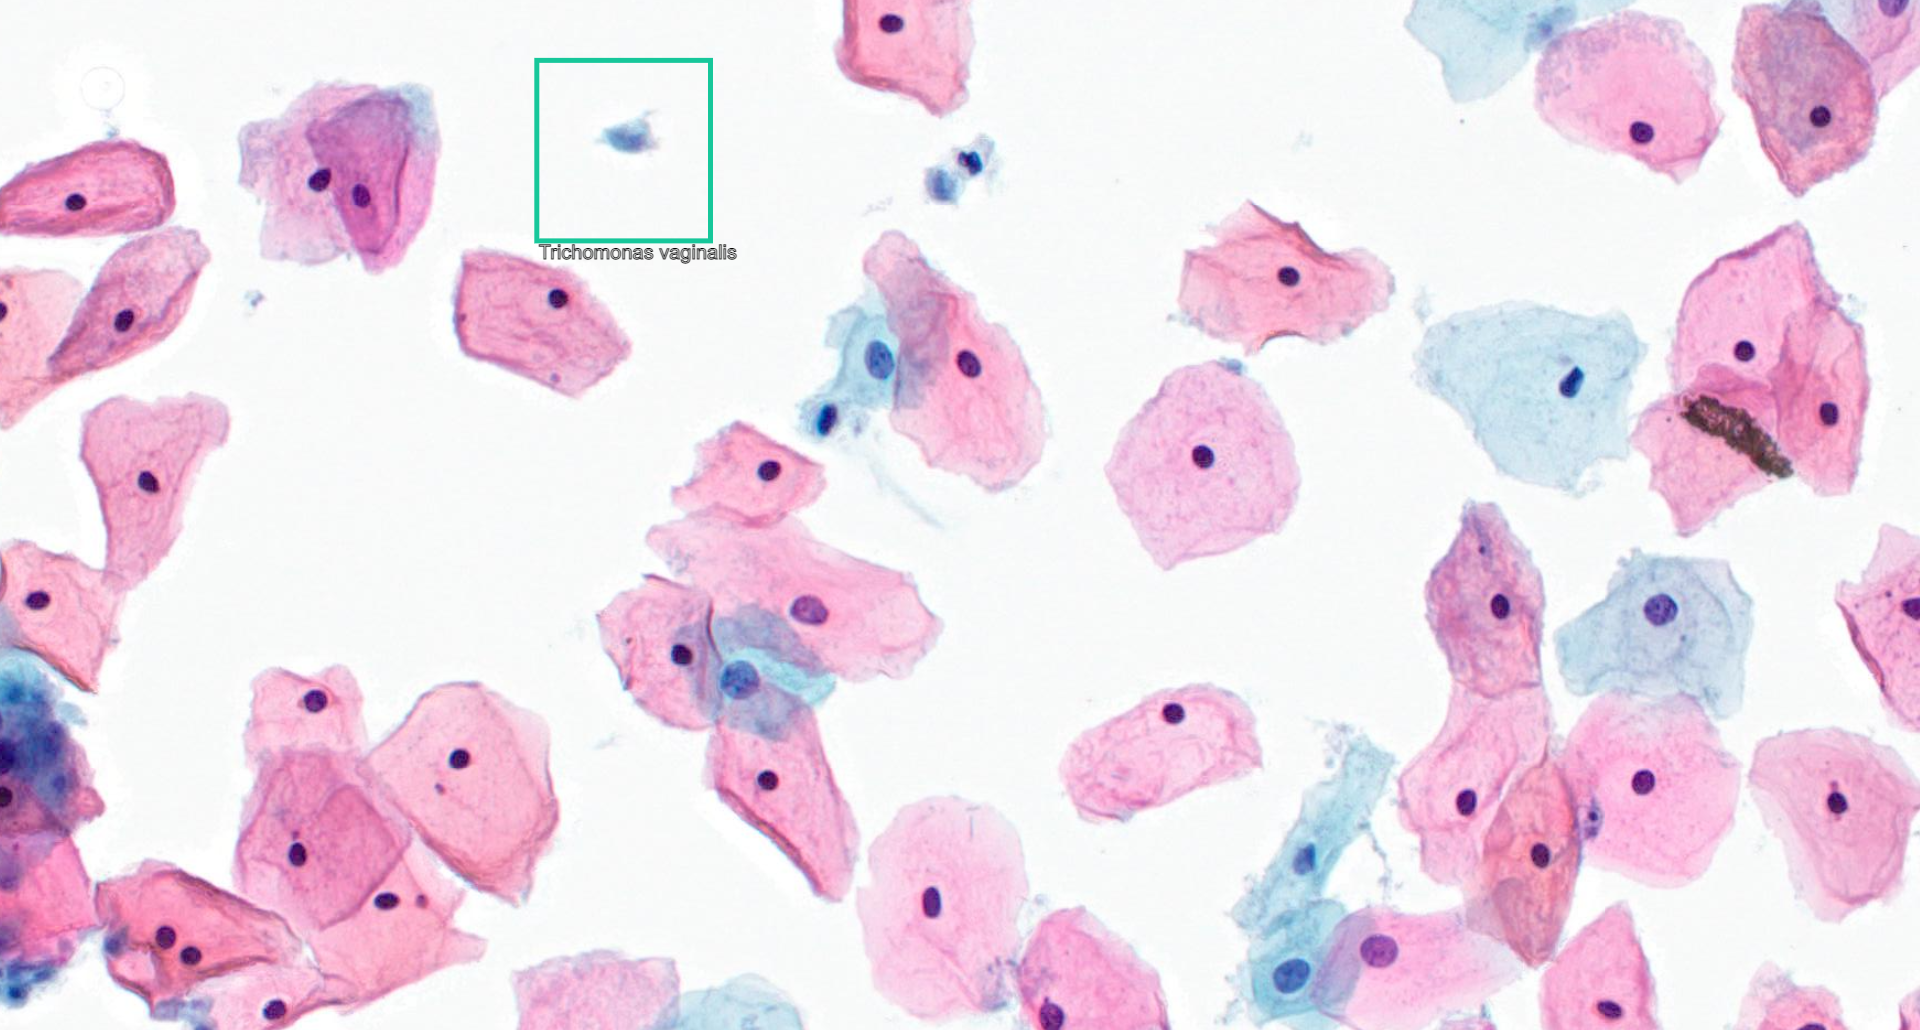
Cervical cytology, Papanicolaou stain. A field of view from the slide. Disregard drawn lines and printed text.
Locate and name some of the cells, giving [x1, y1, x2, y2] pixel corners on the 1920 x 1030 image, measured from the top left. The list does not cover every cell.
1. Superficial squamous cell(s): [171, 24, 501, 349]
2. Trichomonas vaginalis: [537, 60, 711, 241]
3. Trichomonas vaginalis: [886, 119, 993, 245]
4. Superficial squamous cell(s): [1047, 645, 1279, 834]
5. Superficial squamous cell(s): [1132, 151, 1426, 390]
6. Intermediate squamous cell(s): [1196, 875, 1383, 1028]
7. Intermediate squamous cell(s): [1543, 487, 1778, 751]